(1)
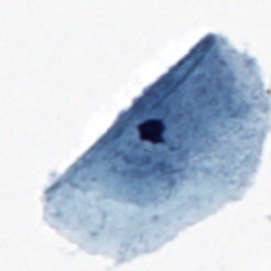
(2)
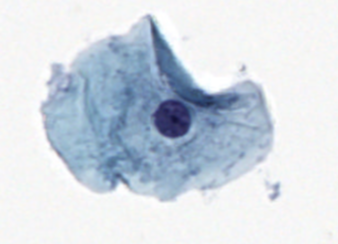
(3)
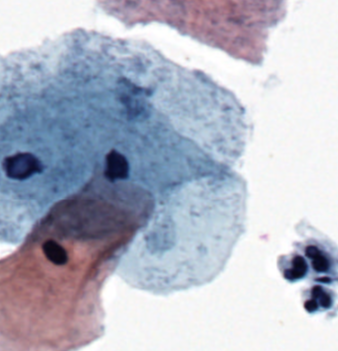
Cervical cytology, Papanicolaou stain.
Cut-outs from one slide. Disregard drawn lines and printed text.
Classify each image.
Image 1: superficial squamous cell(s)
Image 2: intermediate squamous cell(s)
Image 3: shift in flora suggestive of bacterial vaginosis